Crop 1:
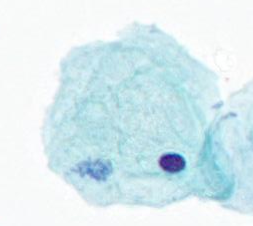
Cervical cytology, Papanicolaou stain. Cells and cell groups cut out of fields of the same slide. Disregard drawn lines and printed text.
{"finding": "superficial squamous cell(s)", "category": "normal cellular component"}
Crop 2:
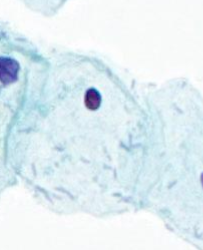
{"finding": "superficial squamous cell(s)", "category": "normal cellular component"}
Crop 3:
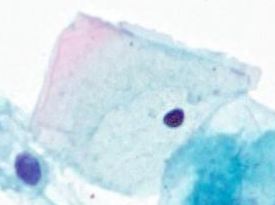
{"finding": "superficial squamous cell(s)", "category": "normal cellular component"}
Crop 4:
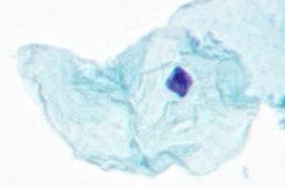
{"finding": "ASC-US", "category": "epithelial cell abnormality, squamous"}